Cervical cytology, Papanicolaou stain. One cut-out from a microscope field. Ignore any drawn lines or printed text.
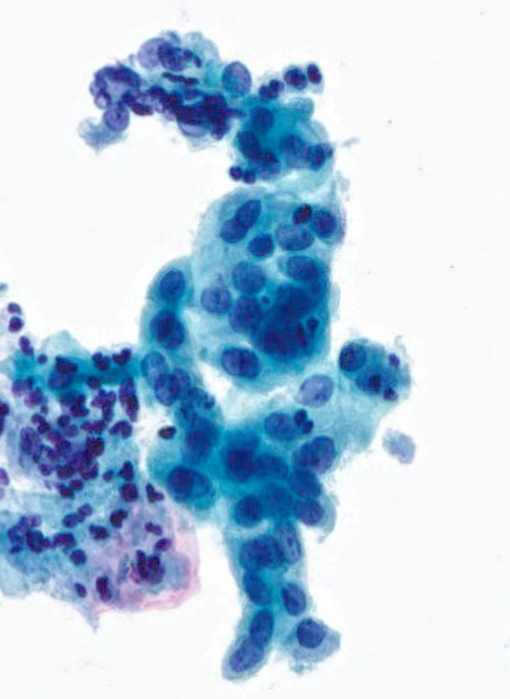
{"finding": "ASC-H", "category": "epithelial cell abnormality, squamous"}